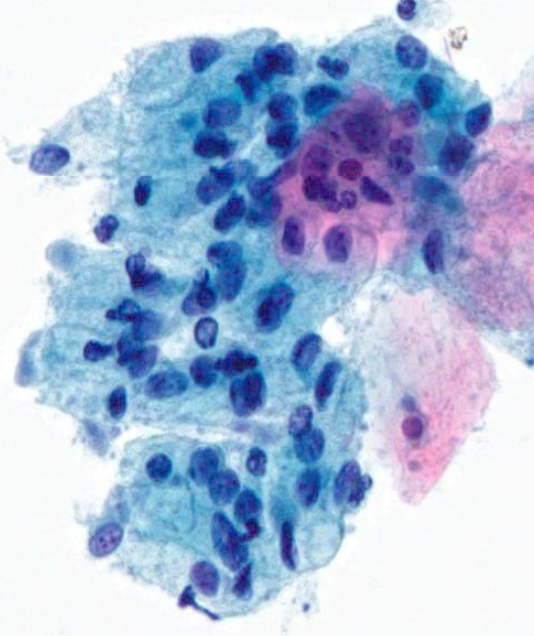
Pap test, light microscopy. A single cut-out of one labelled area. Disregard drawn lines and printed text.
{"finding": "endocervical cell(s)", "category": "normal cellular component"}